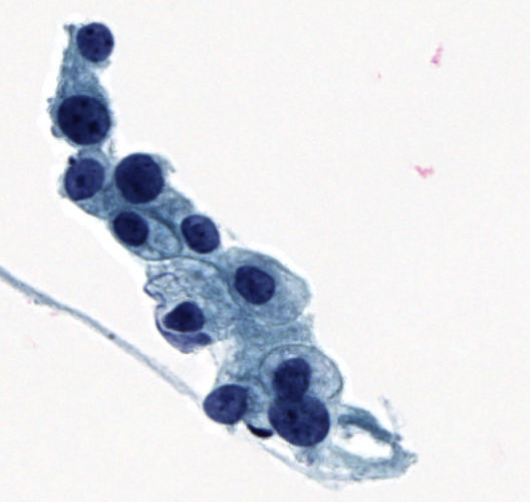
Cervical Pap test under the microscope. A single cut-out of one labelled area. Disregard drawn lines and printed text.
Seen here: low-grade squamous intraepithelial lesion (LSIL) (category: epithelial cell abnormality, squamous).